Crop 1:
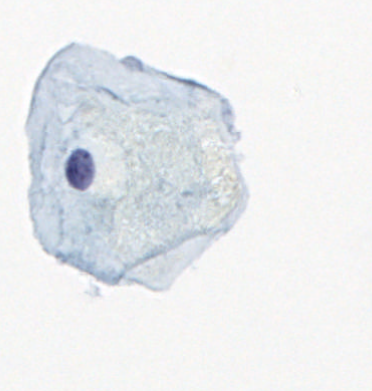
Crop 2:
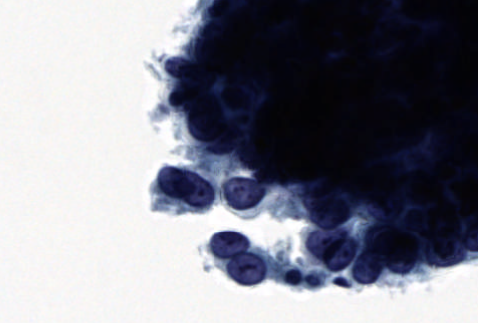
Papanicolaou-stained cervical cytology.
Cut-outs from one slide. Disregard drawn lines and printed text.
Crop 1: intermediate squamous cell(s)
Crop 2: atypical squamous cells, cannot exclude HSIL (ASC-H)